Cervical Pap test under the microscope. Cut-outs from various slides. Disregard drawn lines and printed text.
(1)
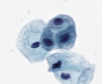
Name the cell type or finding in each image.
Squamous metaplasia.
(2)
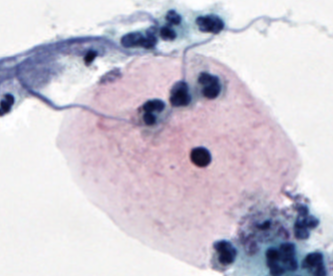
Seen here: superficial squamous cell(s) (category: normal cellular component).
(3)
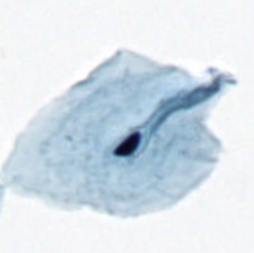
Read as superficial squamous cell(s).
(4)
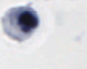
Read as polymorphonuclear neutrophil(s).
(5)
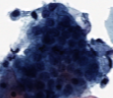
Endocervical cell(s). Category: normal cellular component.
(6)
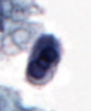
Histiocyte(s).
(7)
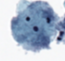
This shows shift in flora suggestive of bacterial vaginosis.
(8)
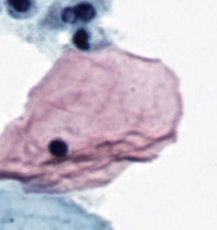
Superficial squamous cell(s).